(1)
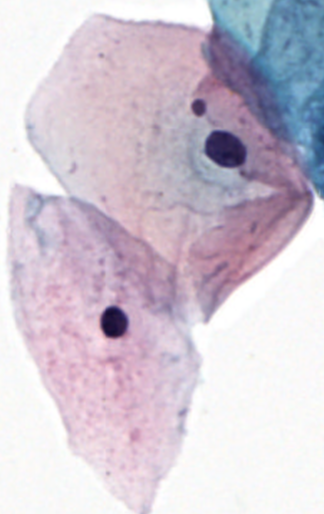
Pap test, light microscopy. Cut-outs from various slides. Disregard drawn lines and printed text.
Finding: superficial squamous cell(s)
Category: normal cellular component
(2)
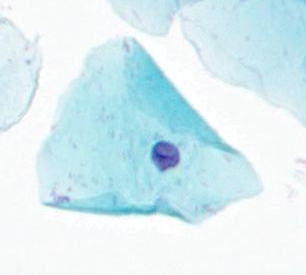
Finding: intermediate squamous cell(s)
Category: normal cellular component
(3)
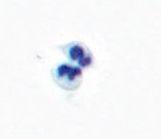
Finding: polymorphonuclear neutrophil(s)
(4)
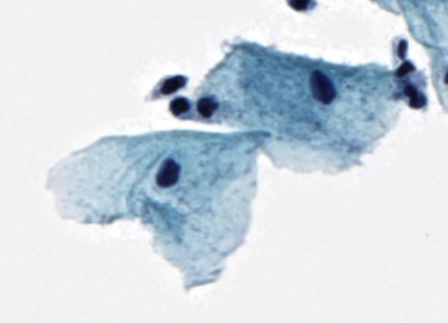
Finding: intermediate squamous cell(s)
Category: normal cellular component
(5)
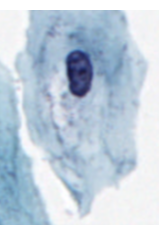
Finding: intermediate squamous cell(s)
Category: normal cellular component